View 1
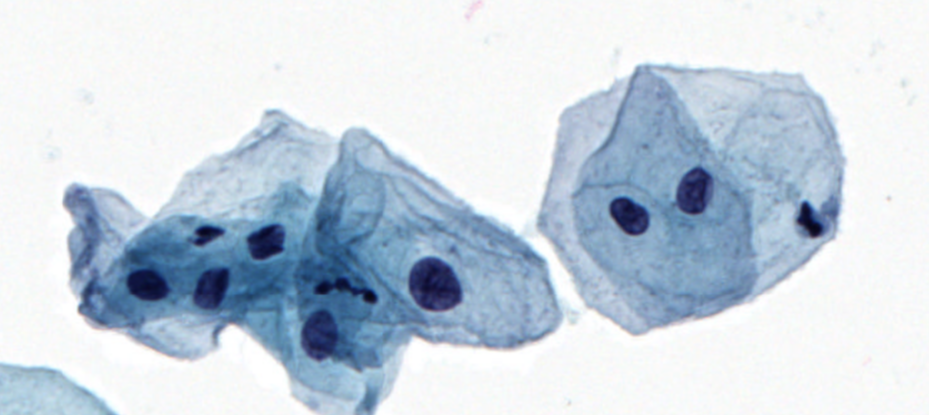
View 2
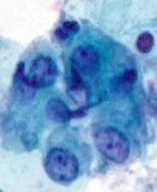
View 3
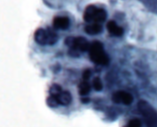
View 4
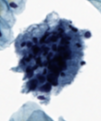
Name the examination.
Papanicolaou-stained cervical cytology.
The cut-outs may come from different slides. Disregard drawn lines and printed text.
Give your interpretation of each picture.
View 1: intermediate squamous cell(s)
View 2: endocervical glandular cell(s)
View 3: polymorphonuclear neutrophil(s)
View 4: endocervical glandular cell(s)